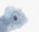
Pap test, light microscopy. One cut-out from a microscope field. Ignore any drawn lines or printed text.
Finding: squamous cell(s) with a perinuclear halo